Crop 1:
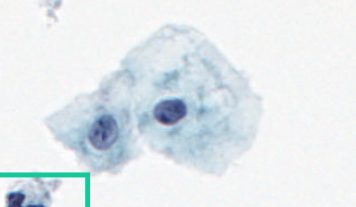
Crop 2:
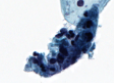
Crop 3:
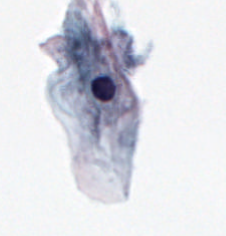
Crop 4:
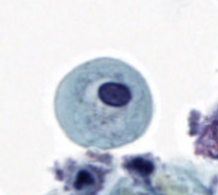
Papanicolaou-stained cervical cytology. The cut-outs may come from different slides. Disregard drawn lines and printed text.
Crop 1: intermediate squamous cell(s)
Crop 2: ASC-US
Crop 3: superficial squamous cell(s)
Crop 4: parabasal cell(s)